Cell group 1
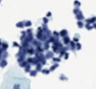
Pap test, light microscopy.
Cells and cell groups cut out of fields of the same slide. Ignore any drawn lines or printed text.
Read as polymorphonuclear neutrophil(s).
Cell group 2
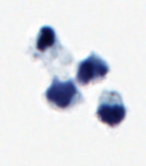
This shows polymorphonuclear neutrophil(s).
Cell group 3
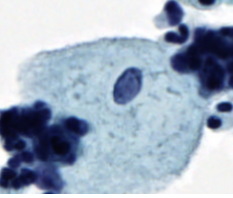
Seen here: intermediate squamous cell(s) (category: normal cellular component).
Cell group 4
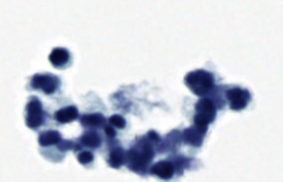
The finding here is polymorphonuclear neutrophil(s).
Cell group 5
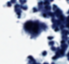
Interpretation: Actinomyces spp.
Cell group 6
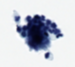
Actinomyces spp.
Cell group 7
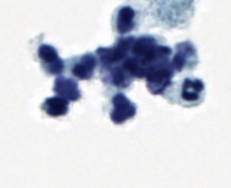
This shows polymorphonuclear neutrophil(s).
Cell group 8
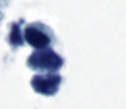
The finding here is polymorphonuclear neutrophil(s).